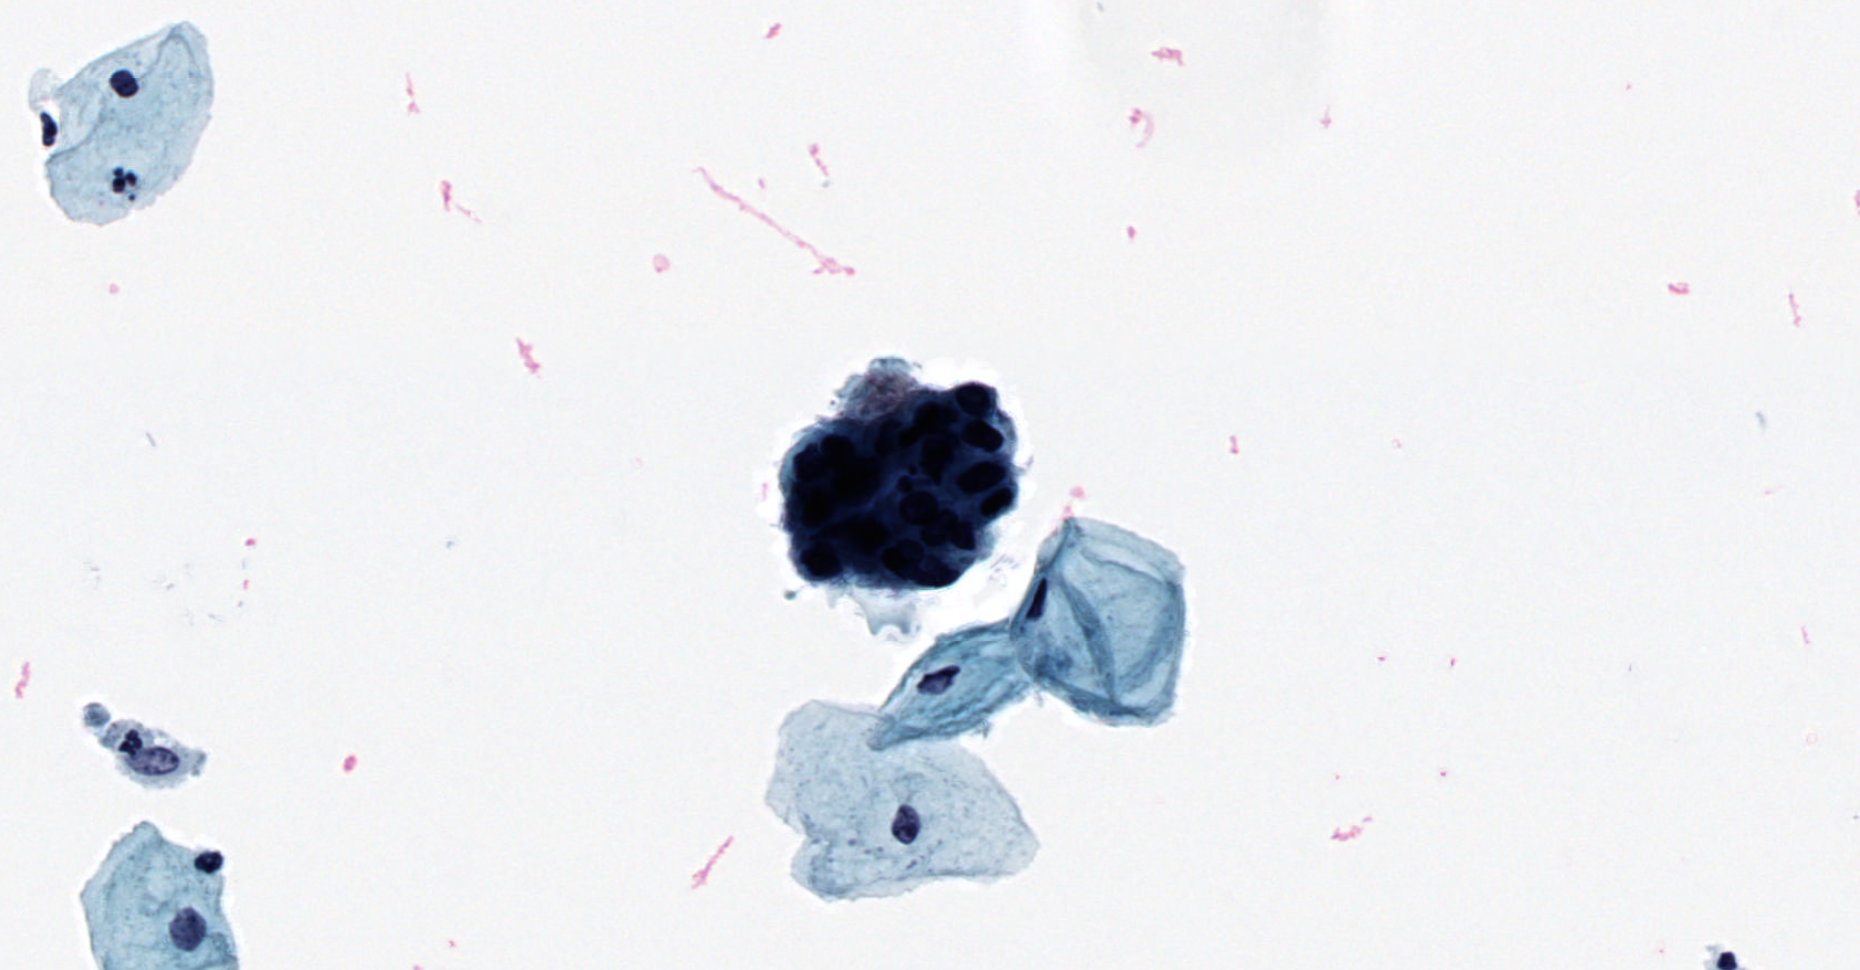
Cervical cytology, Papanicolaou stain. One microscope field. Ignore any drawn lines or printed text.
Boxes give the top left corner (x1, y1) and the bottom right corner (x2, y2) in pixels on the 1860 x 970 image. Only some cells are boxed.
1. High-grade squamous intraepithelial lesion (HSIL): x1=715, y1=350, x2=1098, y2=629